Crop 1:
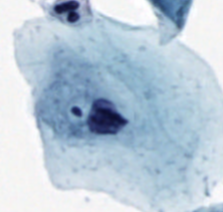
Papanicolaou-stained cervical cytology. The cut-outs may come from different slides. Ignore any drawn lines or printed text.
Intermediate squamous cell(s).
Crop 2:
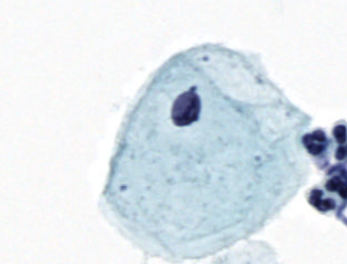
Read as intermediate squamous cell(s).
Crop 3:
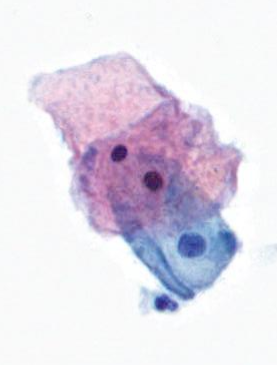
This shows Gardnerella vaginalis.
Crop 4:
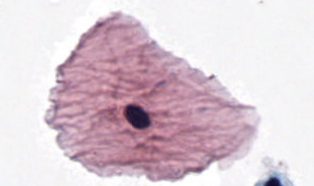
Superficial squamous cell(s). Category: normal cellular component.
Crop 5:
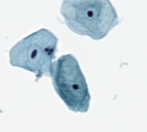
Read as intermediate squamous cell(s).